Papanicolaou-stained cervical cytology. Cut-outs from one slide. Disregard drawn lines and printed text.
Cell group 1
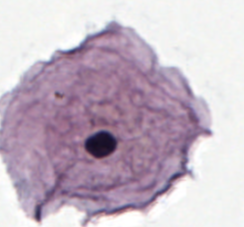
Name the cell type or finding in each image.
Read as superficial squamous cell(s).
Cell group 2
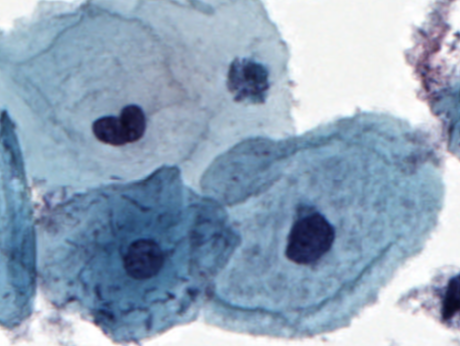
This shows intermediate squamous cell(s).
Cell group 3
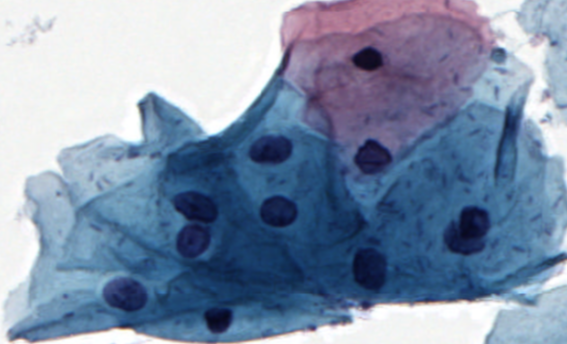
The finding here is squamous cell(s) with repair.
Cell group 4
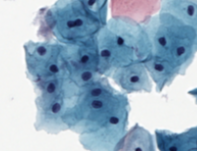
This shows intermediate squamous cell(s).
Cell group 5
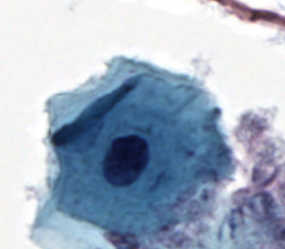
Intermediate squamous cell(s). Category: normal cellular component.
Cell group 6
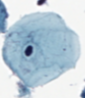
Seen here: superficial squamous cell(s) (category: normal cellular component).
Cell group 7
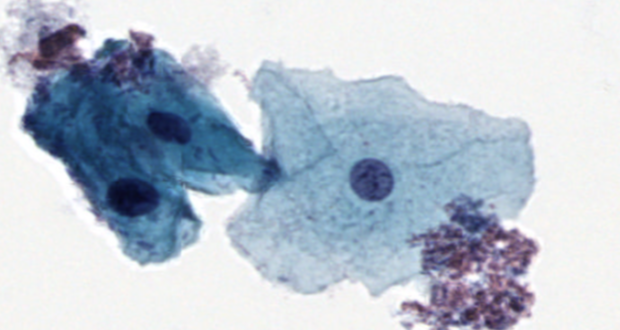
Intermediate squamous cell(s).
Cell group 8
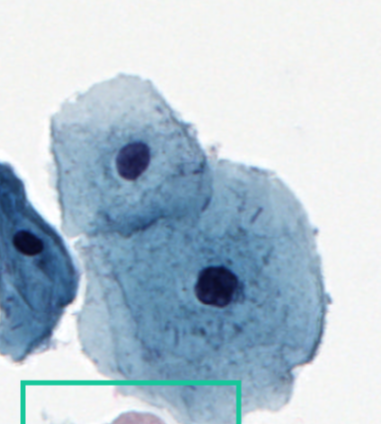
Read as intermediate squamous cell(s).